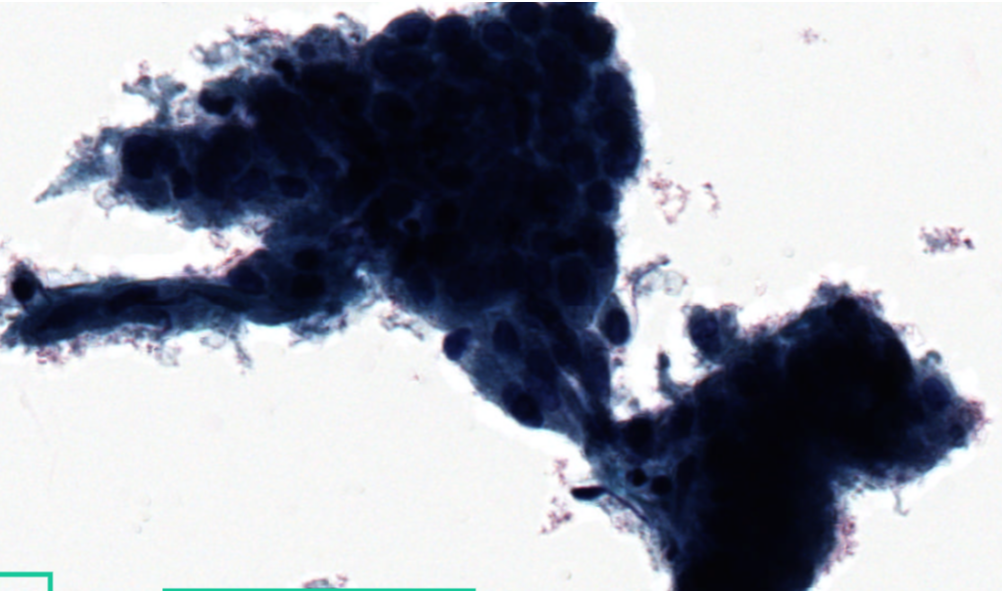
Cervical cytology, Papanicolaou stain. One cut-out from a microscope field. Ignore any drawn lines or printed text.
Finding: endometrial cells